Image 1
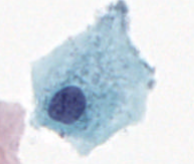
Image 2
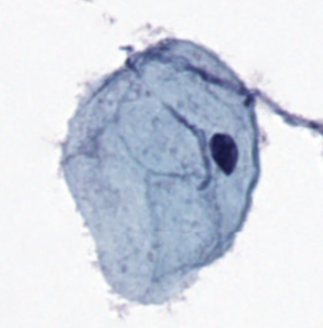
Cervical Pap test under the microscope.
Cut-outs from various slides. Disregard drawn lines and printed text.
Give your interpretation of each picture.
Image 1: intermediate squamous cell(s)
Image 2: superficial squamous cell(s)